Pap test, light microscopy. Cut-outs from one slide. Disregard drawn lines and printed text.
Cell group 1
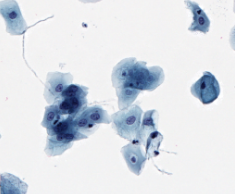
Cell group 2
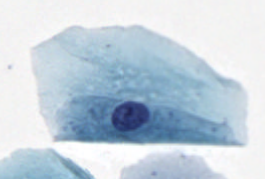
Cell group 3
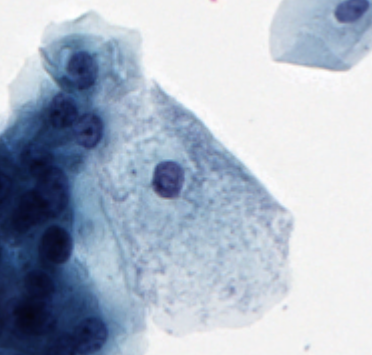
Cell group 1: fungal organisms morphologically consistent with Candida spp.
Cell group 2: intermediate squamous cell(s)
Cell group 3: intermediate squamous cell(s)